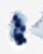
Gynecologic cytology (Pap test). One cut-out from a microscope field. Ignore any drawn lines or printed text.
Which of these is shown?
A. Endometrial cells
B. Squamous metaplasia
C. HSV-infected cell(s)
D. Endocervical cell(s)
B. Squamous metaplasia